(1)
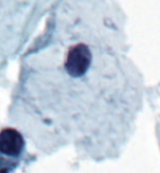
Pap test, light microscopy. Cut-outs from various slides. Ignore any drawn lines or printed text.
Read as intermediate squamous cell(s).
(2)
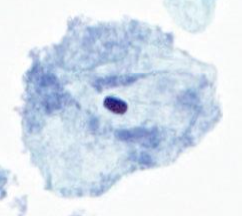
The finding here is Gardnerella vaginalis (shift in flora suggestive of bacterial vaginosis).
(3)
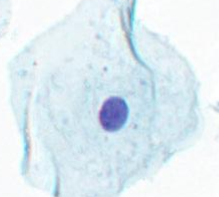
Interpretation: intermediate squamous cell(s).
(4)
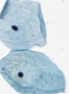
This shows superficial squamous cell(s).